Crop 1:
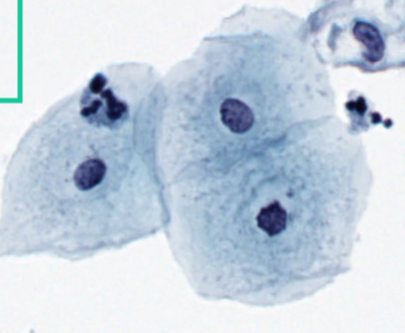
Papanicolaou-stained cervical cytology.
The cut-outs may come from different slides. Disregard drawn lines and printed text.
Finding: intermediate squamous cell(s)
Category: normal cellular component
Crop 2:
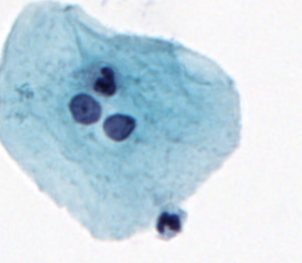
Finding: intermediate squamous cell(s)
Category: normal cellular component
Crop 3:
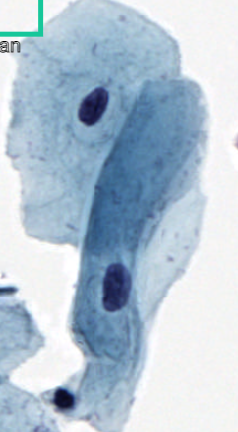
Finding: intermediate squamous cell(s)
Category: normal cellular component
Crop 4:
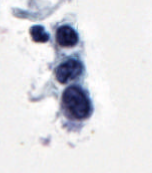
Finding: neutrophil(s)
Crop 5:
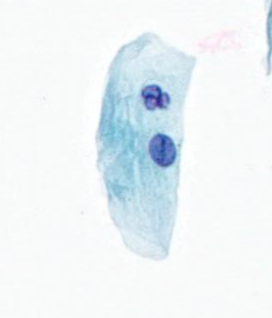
Finding: intermediate squamous cell(s)
Category: normal cellular component
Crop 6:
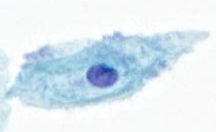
Finding: shift in flora suggestive of bacterial vaginosis
Category: organism
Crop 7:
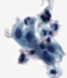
Finding: squamous metaplasia
Category: non-neoplastic finding
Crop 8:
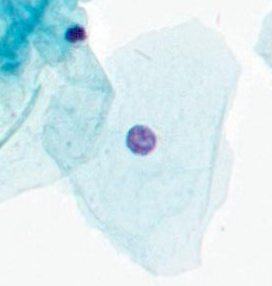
Finding: intermediate squamous cell(s)
Category: normal cellular component